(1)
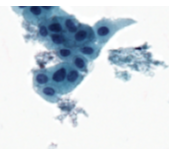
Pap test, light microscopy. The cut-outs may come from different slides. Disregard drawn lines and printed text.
Squamous metaplasia.
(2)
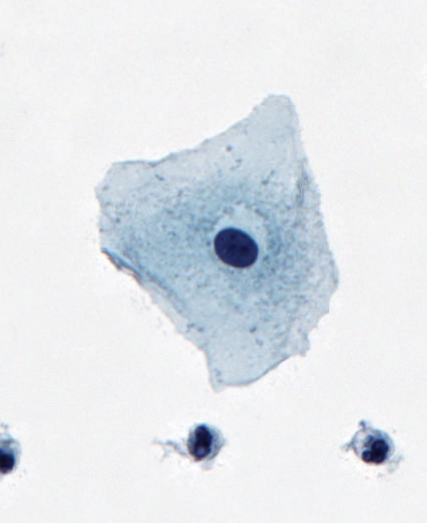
Intermediate squamous cell(s).
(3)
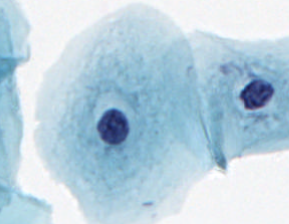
Intermediate squamous cell(s). Category: normal cellular component.
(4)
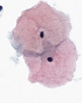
Superficial squamous cell(s). Category: normal cellular component.